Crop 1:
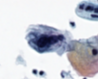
Gynecologic cytology (Pap test).
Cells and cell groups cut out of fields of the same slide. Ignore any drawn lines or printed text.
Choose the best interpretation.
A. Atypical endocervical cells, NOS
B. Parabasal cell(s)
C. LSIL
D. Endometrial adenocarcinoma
C. LSIL
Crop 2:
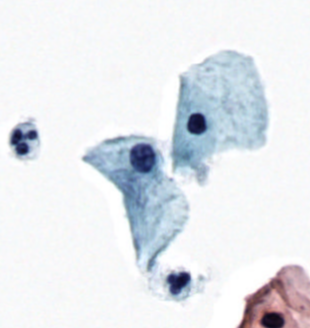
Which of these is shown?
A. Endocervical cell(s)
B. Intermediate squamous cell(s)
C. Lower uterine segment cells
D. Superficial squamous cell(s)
B. Intermediate squamous cell(s)